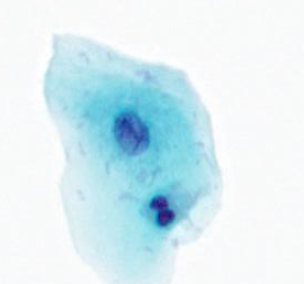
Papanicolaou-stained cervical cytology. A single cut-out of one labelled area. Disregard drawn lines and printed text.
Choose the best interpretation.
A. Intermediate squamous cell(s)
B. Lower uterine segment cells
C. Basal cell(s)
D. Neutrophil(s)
A. Intermediate squamous cell(s)